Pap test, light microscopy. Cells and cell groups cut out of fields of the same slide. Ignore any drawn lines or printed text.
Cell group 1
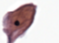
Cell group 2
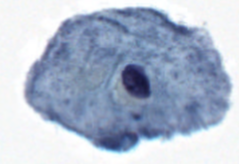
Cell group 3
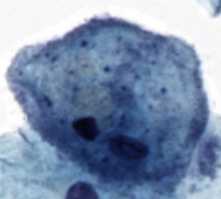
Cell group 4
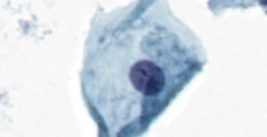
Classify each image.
Cell group 1: superficial squamous cell(s)
Cell group 2: intermediate squamous cell(s)
Cell group 3: intermediate squamous cell(s)
Cell group 4: intermediate squamous cell(s)